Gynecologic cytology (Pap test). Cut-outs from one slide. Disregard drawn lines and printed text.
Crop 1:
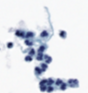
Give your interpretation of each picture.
The finding here is polymorphonuclear neutrophil(s).
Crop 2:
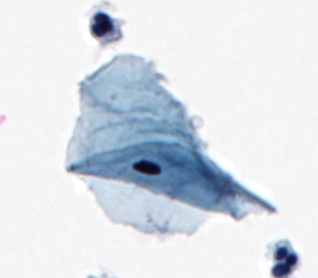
Seen here: superficial squamous cell(s) (category: normal cellular component).
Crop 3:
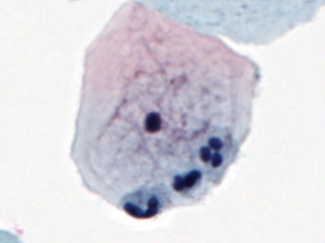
This shows superficial squamous cell(s).
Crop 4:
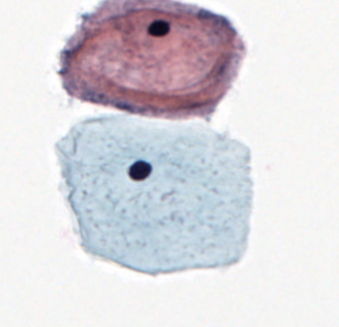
Seen here: superficial squamous cell(s) (category: normal cellular component).
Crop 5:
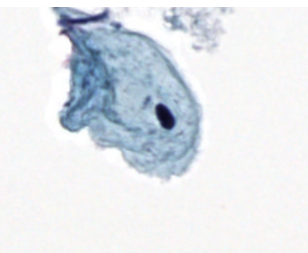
Superficial squamous cell(s).
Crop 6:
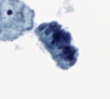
Read as endocervical cell(s).